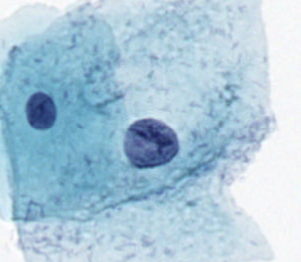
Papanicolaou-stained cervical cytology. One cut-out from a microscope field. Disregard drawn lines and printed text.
Intermediate squamous cell(s). Category: normal cellular component.